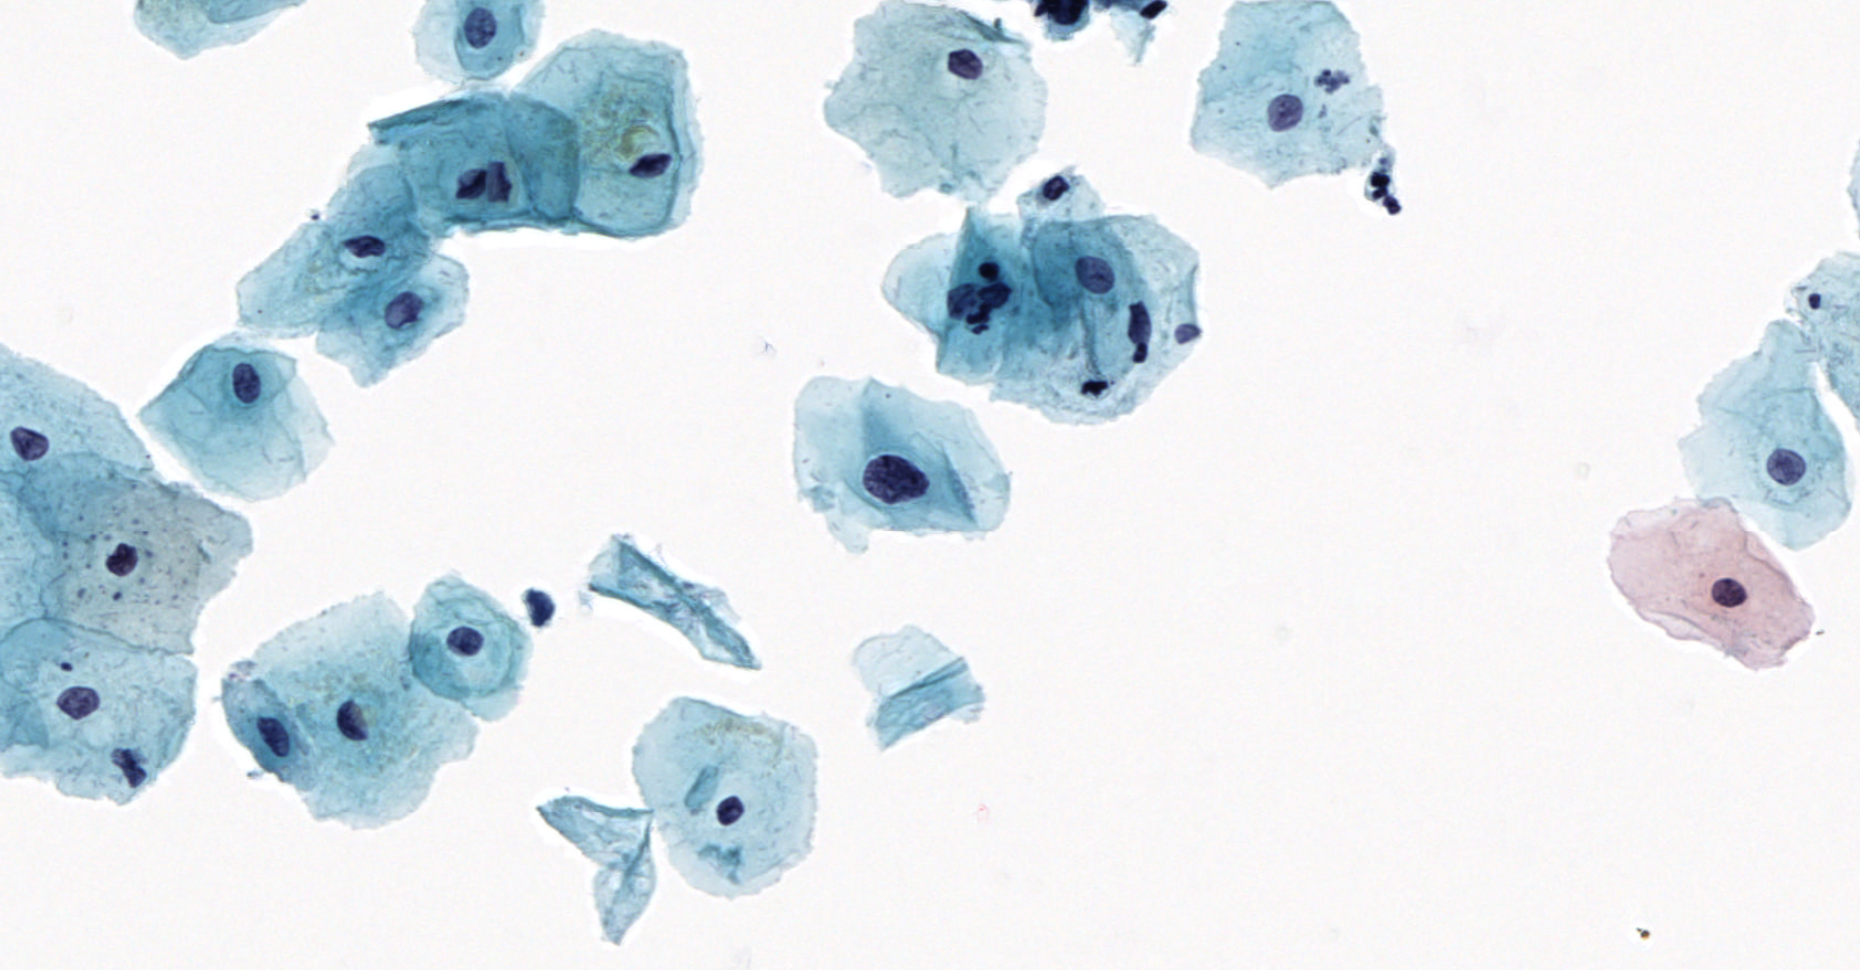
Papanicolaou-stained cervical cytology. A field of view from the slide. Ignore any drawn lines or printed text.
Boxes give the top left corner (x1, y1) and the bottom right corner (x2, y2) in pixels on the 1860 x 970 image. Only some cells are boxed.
- x1=0, y1=578, x2=264, y2=869: intermediate squamous cell(s)
- x1=122, y1=296, x2=415, y2=504: intermediate squamous cell(s)
- x1=400, y1=556, x2=590, y2=768: intermediate squamous cell(s)
- x1=607, y1=646, x2=861, y2=923: superficial squamous cell(s)
- x1=731, y1=368, x2=1091, y2=574: ASC-US
- x1=1158, y1=0, x2=1484, y2=233: intermediate squamous cell(s)